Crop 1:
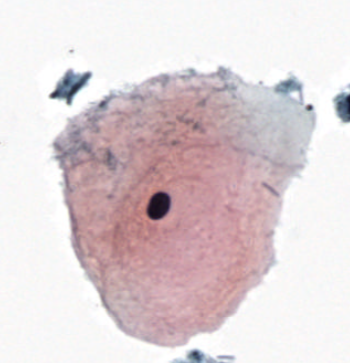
Gynecologic cytology (Pap test).
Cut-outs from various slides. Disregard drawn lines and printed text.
Seen here: superficial squamous cell(s) (category: normal cellular component).
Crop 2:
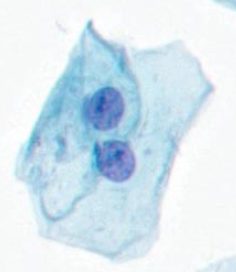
Seen here: intermediate squamous cell(s) (category: normal cellular component).
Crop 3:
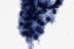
Interpretation: polymorphonuclear neutrophil(s).
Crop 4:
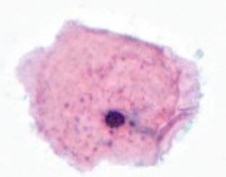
Superficial squamous cell(s). Category: normal cellular component.
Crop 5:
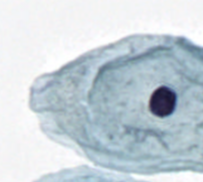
Read as superficial squamous cell(s).